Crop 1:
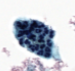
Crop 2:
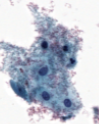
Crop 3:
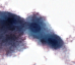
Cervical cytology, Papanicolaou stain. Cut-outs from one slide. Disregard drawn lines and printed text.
Crop 1: neutrophil(s)
Crop 2: squamous metaplasia
Crop 3: squamous metaplasia